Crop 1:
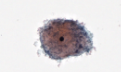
Cervical Pap test under the microscope.
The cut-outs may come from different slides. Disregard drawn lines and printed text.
Seen here: superficial squamous cell(s) (category: normal cellular component).
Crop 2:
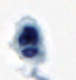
Read as neutrophil(s).
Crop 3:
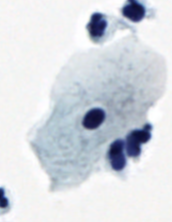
Seen here: superficial squamous cell(s) (category: normal cellular component).